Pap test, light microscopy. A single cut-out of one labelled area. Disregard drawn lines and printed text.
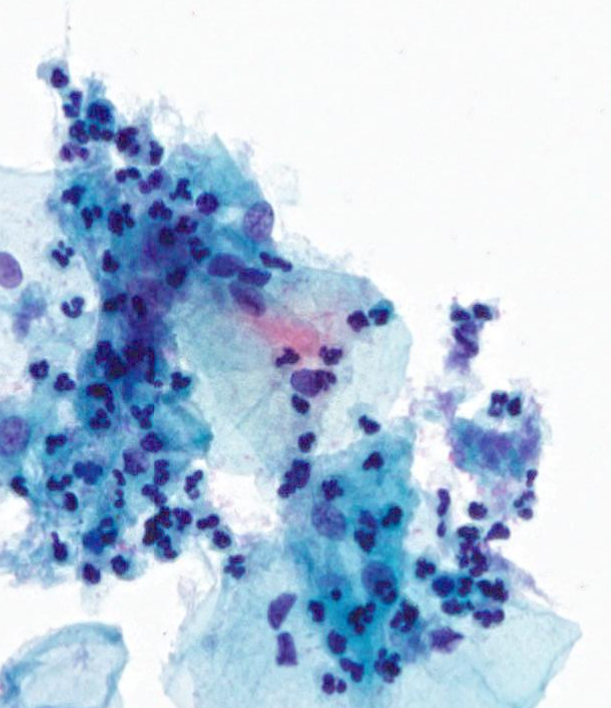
Polymorphonuclear neutrophil(s).